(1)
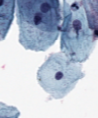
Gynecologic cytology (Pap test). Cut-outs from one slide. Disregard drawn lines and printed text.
Read as intermediate squamous cell(s).
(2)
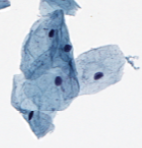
Interpretation: intermediate squamous cell(s).
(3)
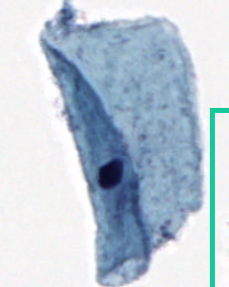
Interpretation: intermediate squamous cell(s).
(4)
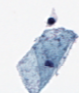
Intermediate squamous cell(s).
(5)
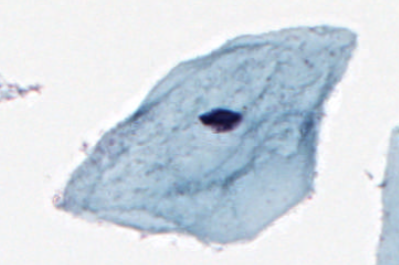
This shows superficial squamous cell(s).
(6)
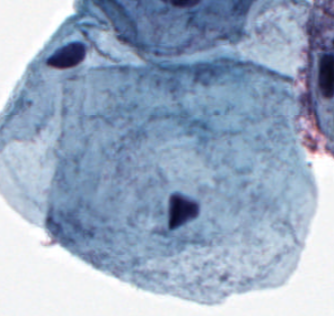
Intermediate squamous cell(s). Category: normal cellular component.